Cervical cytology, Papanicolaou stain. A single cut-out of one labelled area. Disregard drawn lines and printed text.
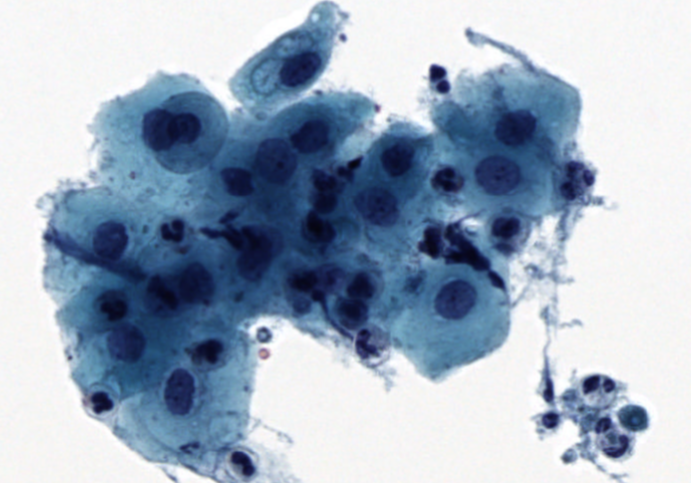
Seen here: squamous metaplasia (category: non-neoplastic finding).